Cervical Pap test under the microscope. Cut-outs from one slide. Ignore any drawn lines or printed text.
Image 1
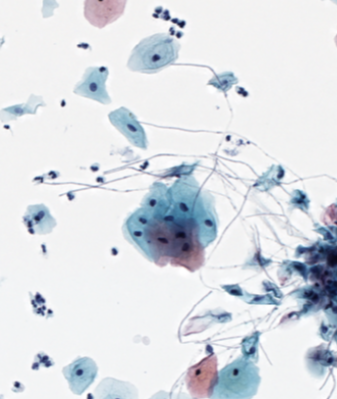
Interpretation: Candida spp.
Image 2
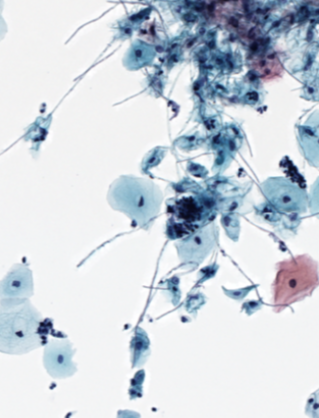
The finding here is Candida spp.